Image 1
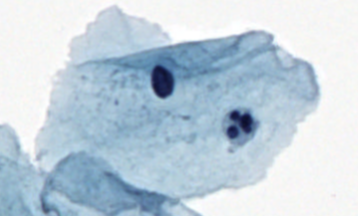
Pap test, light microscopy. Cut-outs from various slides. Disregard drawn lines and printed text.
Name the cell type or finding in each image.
Seen here: intermediate squamous cell(s) (category: normal cellular component).
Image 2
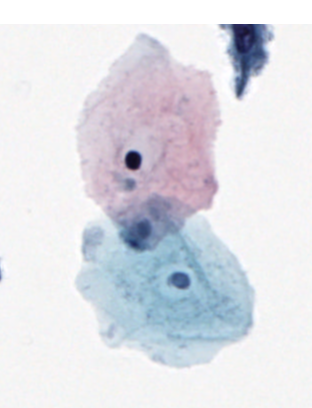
Seen here: superficial squamous cell(s) (category: normal cellular component).
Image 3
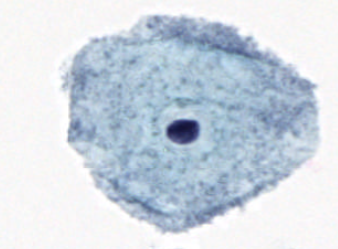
Gardnerella vaginalis.
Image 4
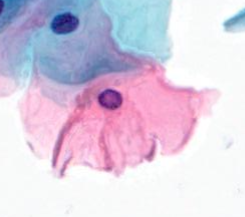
This shows superficial squamous cell(s).
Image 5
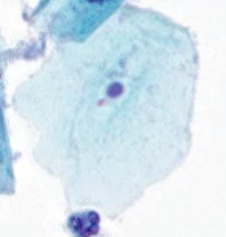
The finding here is superficial squamous cell(s).
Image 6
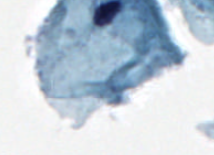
Seen here: superficial squamous cell(s) (category: normal cellular component).